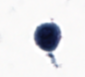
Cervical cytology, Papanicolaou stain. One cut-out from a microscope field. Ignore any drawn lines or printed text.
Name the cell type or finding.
Seen here: cell(s) infected with herpes simplex virus (HSV) (category: organism).